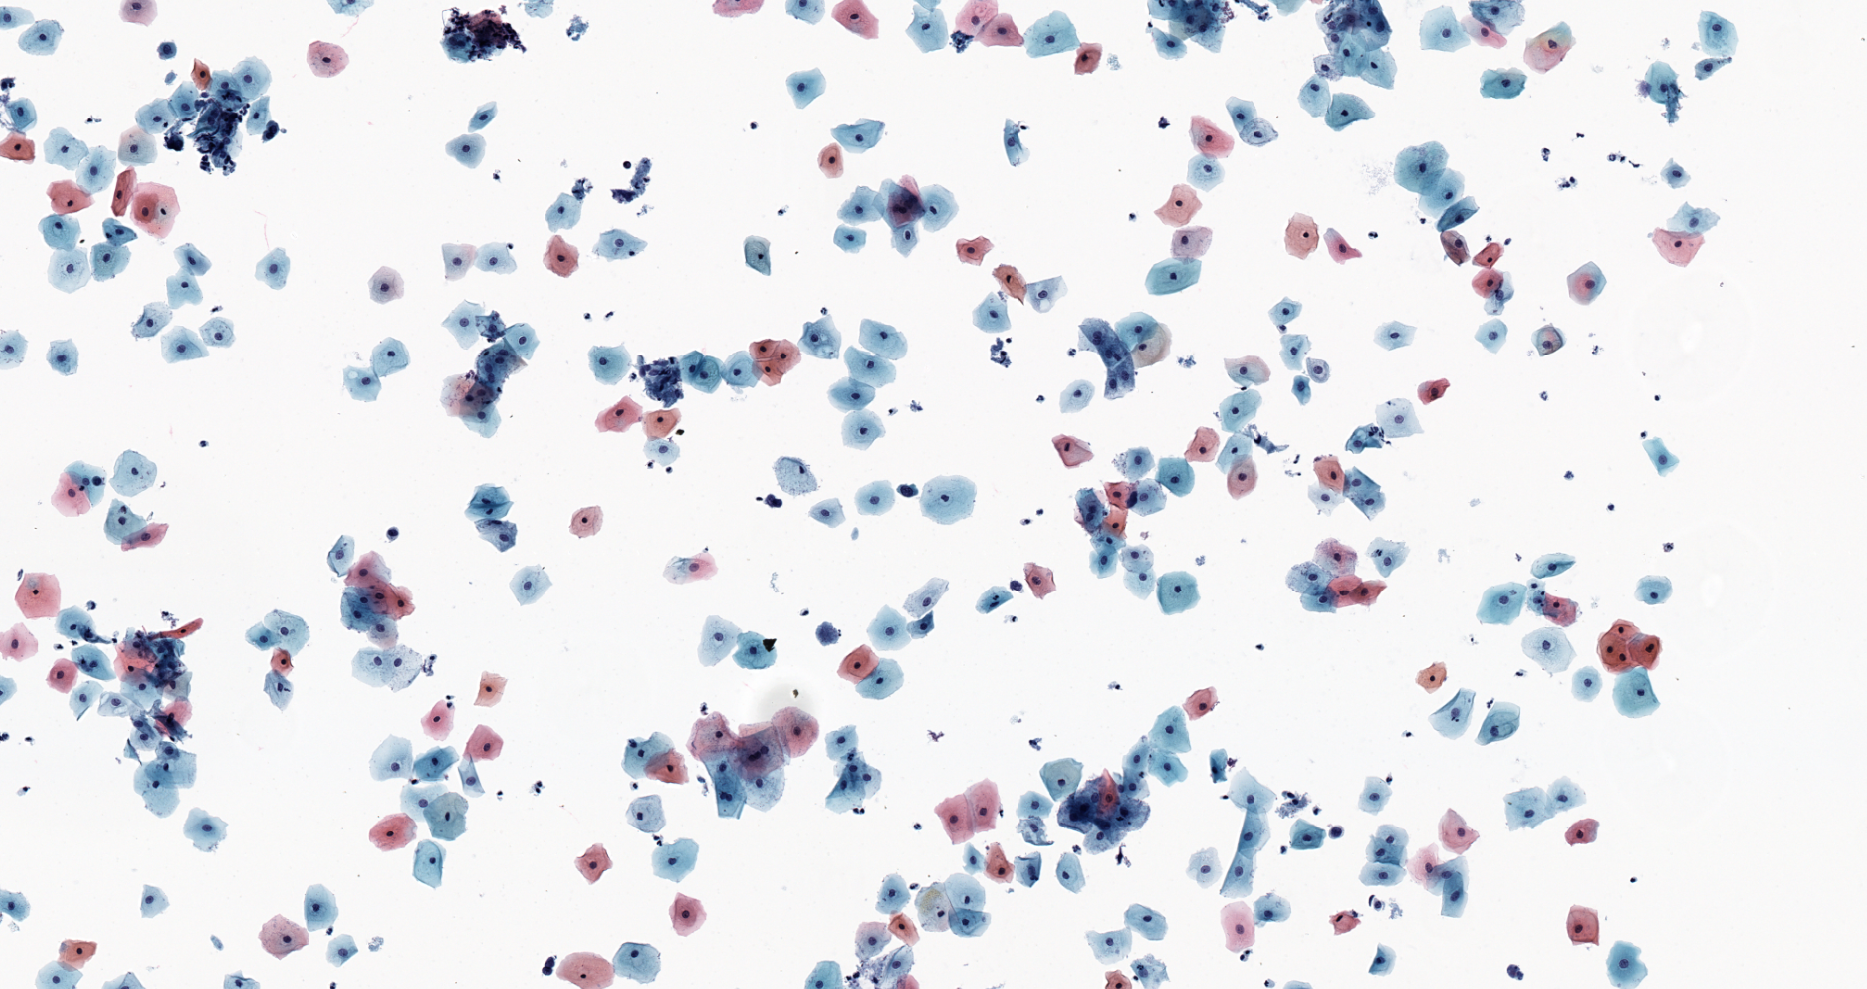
Pap test, light microscopy.
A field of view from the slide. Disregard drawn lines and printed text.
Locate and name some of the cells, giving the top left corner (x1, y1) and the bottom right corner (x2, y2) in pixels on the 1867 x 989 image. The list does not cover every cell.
Superficial squamous cell(s) at x1=917, y1=765, x2=1028, y2=864